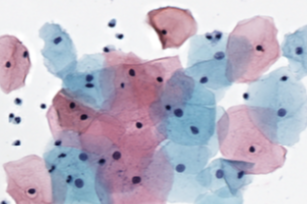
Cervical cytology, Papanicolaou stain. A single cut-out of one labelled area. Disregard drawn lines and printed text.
Superficial squamous cell(s). Category: normal cellular component.